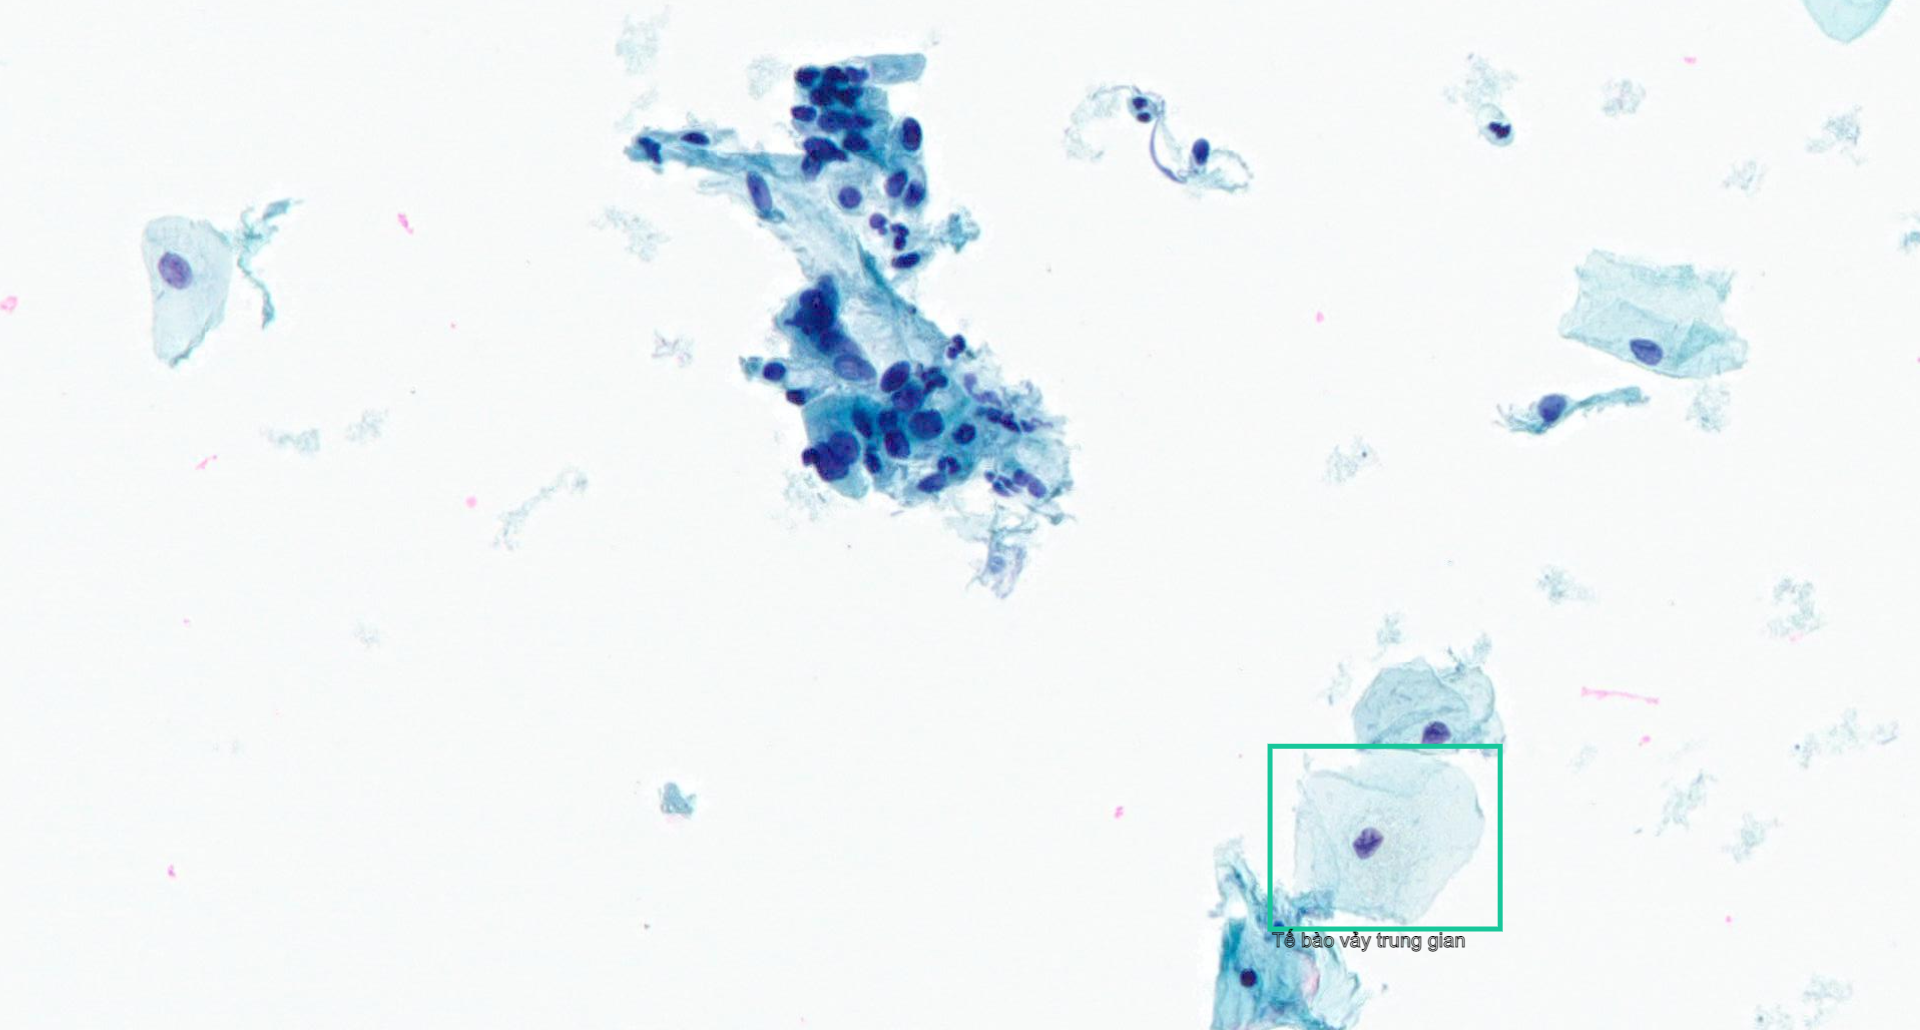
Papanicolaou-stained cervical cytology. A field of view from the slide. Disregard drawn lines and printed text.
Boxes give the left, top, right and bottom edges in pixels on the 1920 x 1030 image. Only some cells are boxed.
1. Intermediate squamous cell(s): left=92, top=189, right=302, bottom=406
2. Atypical glandular cells, favor neoplastic (AGC-FN): left=715, top=276, right=988, bottom=523
3. Atypical glandular cells, favor neoplastic (AGC-FN): left=765, top=48, right=954, bottom=264
4. Intermediate squamous cell(s): left=1270, top=746, right=1500, bottom=929
5. Intermediate squamous cell(s): left=1550, top=239, right=1769, bottom=421